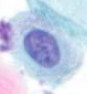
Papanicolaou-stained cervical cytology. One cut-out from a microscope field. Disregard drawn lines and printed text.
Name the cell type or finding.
Seen here: atypical squamous cells, cannot exclude HSIL (ASC-H) (category: epithelial cell abnormality, squamous).